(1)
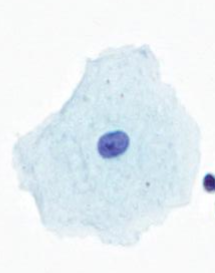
Cervical cytology, Papanicolaou stain.
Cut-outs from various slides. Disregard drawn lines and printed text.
{"finding": "intermediate squamous cell(s)", "category": "normal cellular component"}
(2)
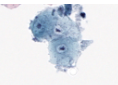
{"finding": "squamous cell(s) with a perinuclear halo"}
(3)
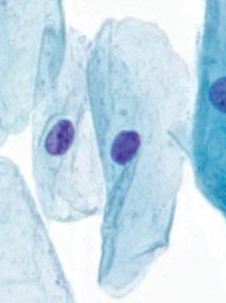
{"finding": "intermediate squamous cell(s)", "category": "normal cellular component"}
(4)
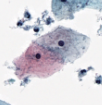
{"finding": "superficial squamous cell(s)", "category": "normal cellular component"}
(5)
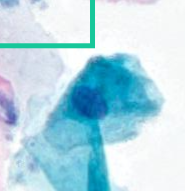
{"finding": "intermediate squamous cell(s)", "category": "normal cellular component"}
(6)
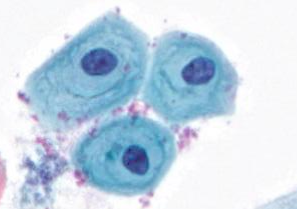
{"finding": "LSIL", "category": "epithelial cell abnormality, squamous"}
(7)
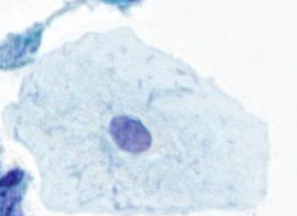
{"finding": "intermediate squamous cell(s)", "category": "normal cellular component"}
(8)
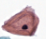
{"finding": "superficial squamous cell(s)", "category": "normal cellular component"}